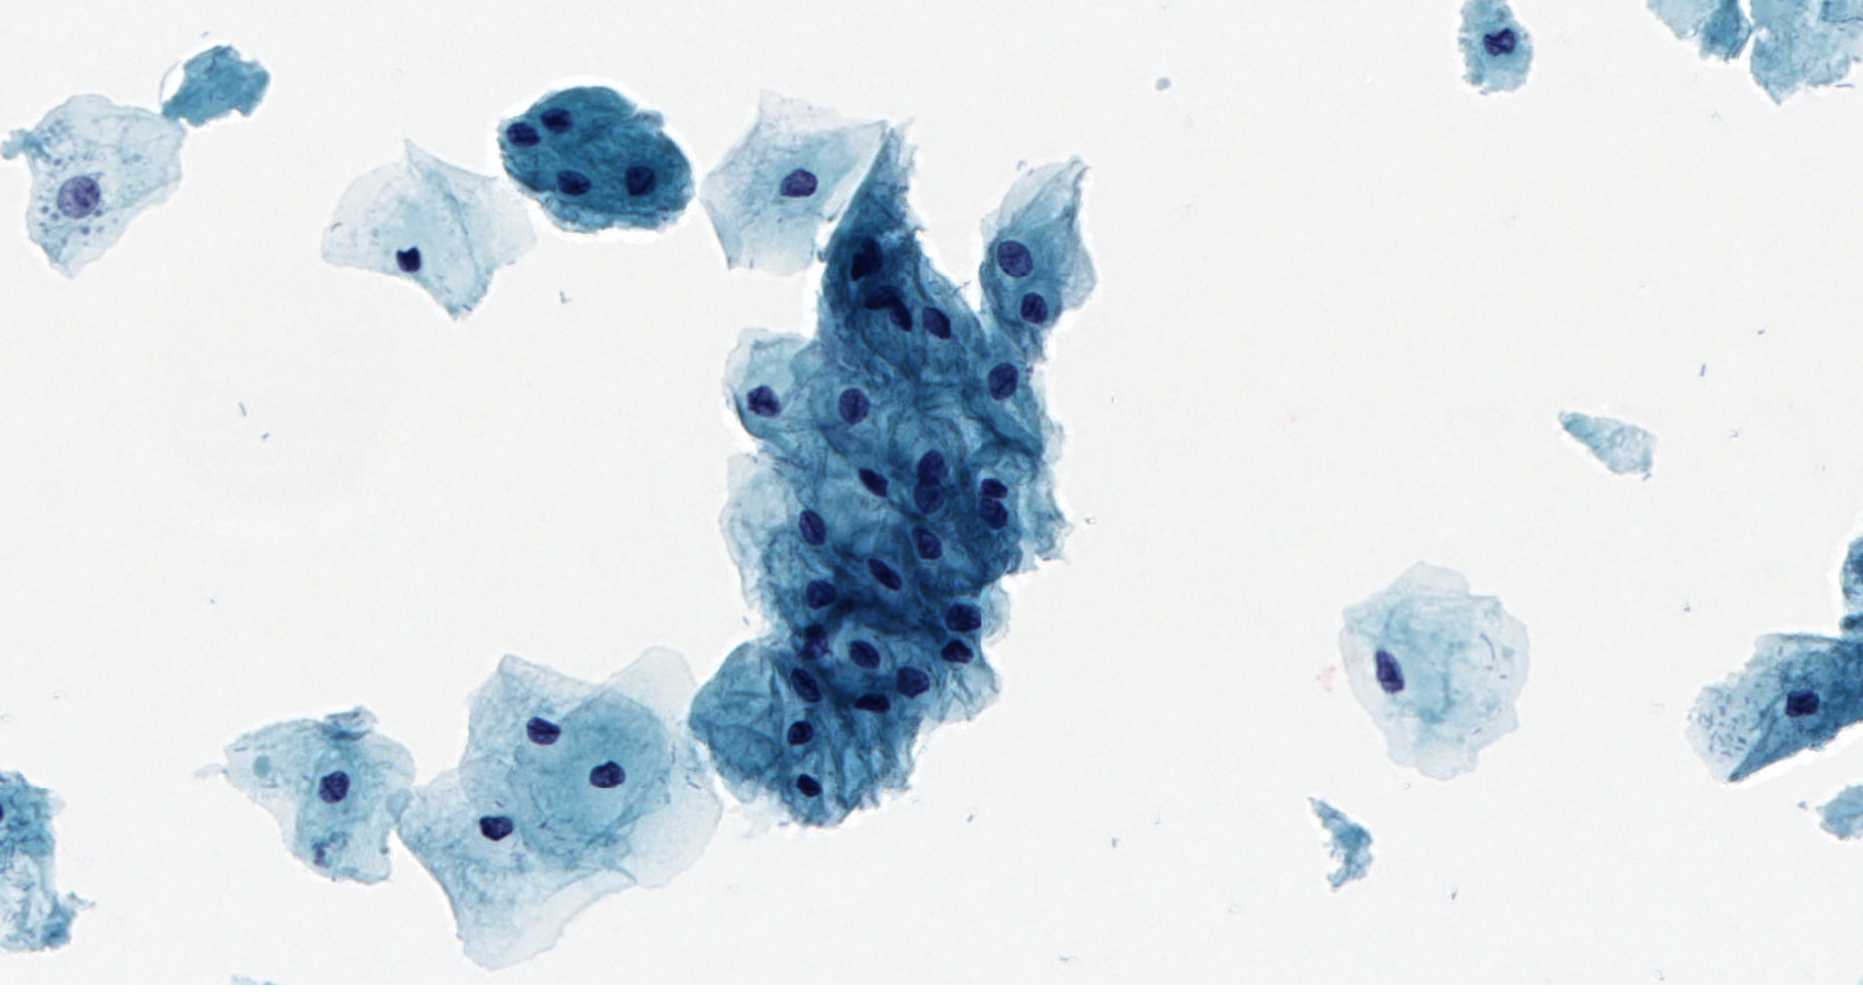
Papanicolaou-stained cervical cytology.
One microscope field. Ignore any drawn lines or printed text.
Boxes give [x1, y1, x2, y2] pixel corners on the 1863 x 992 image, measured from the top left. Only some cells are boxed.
- [18, 71, 237, 296]: intermediate squamous cell(s)
- [1319, 509, 1571, 813]: intermediate squamous cell(s)